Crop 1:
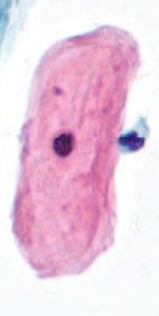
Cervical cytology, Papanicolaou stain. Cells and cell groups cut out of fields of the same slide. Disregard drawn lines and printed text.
The finding here is superficial squamous cell(s).
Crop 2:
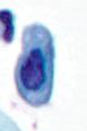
Read as ASC-H.
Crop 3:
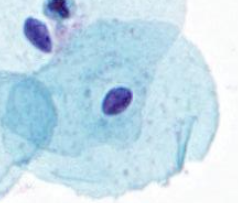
Intermediate squamous cell(s). Category: normal cellular component.
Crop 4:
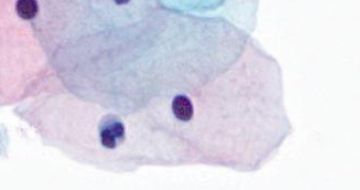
The finding here is superficial squamous cell(s).
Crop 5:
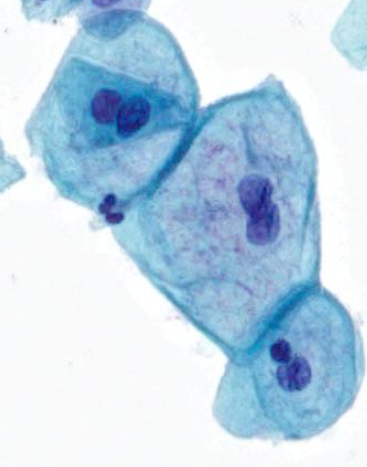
Intermediate squamous cell(s). Category: normal cellular component.